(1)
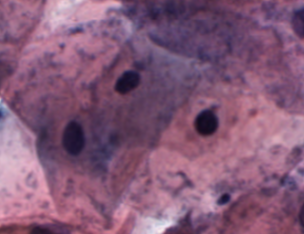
Cervical cytology, Papanicolaou stain.
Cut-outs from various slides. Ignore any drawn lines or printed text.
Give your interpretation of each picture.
Read as superficial squamous cell(s).
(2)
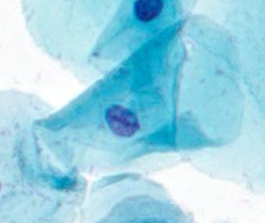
This shows intermediate squamous cell(s).
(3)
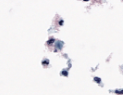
This shows Trichomonas vaginalis.